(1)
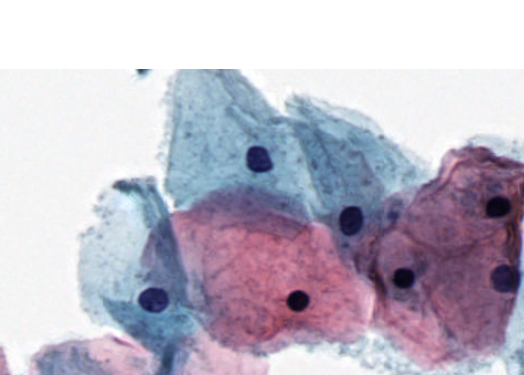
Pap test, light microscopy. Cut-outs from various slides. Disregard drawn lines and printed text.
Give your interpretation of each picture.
The finding here is shift in flora suggestive of bacterial vaginosis.
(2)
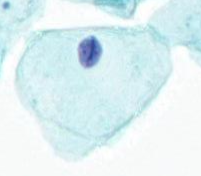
This shows intermediate squamous cell(s).
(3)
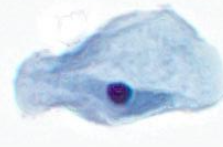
Read as superficial squamous cell(s).
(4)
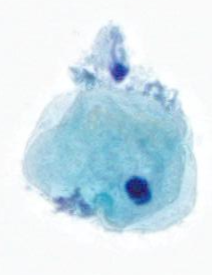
Seen here: superficial squamous cell(s) (category: normal cellular component).
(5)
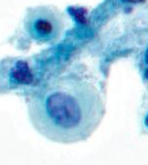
This shows squamous metaplasia.
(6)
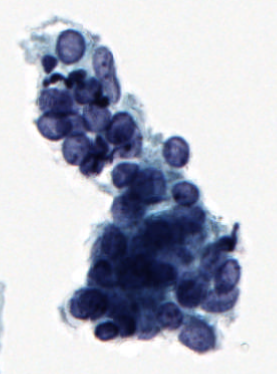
Interpretation: high-grade squamous intraepithelial lesion (HSIL).